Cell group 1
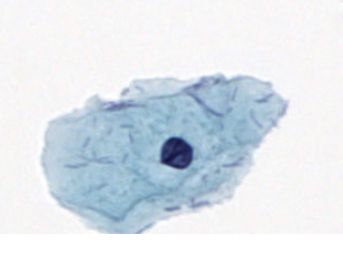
Gynecologic cytology (Pap test).
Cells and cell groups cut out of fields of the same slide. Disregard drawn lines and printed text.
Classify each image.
This shows intermediate squamous cell(s).
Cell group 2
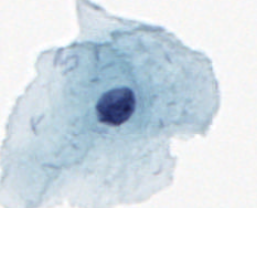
Interpretation: intermediate squamous cell(s).
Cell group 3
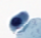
Read as parabasal cell(s).
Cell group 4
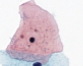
Superficial squamous cell(s). Category: normal cellular component.